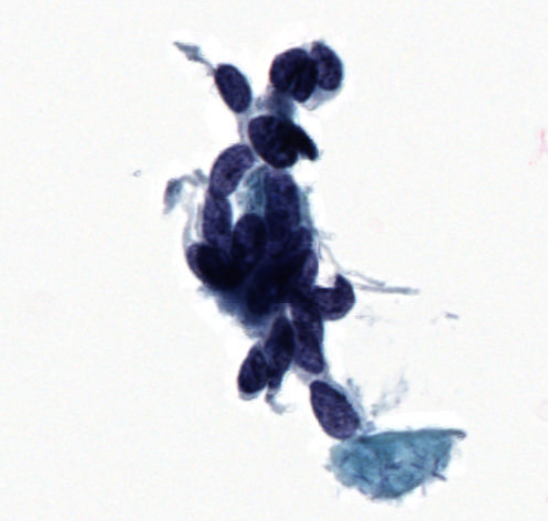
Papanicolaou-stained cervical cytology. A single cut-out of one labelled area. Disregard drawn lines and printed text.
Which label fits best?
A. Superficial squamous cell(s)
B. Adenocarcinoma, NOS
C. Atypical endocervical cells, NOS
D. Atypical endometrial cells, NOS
B. Adenocarcinoma, NOS